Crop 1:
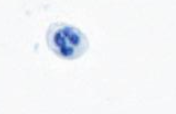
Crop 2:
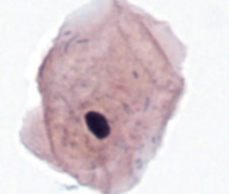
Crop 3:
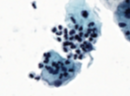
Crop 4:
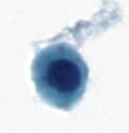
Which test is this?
Pap test, light microscopy.
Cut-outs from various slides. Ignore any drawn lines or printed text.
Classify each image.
Crop 1: polymorphonuclear neutrophil(s)
Crop 2: superficial squamous cell(s)
Crop 3: polymorphonuclear neutrophil(s)
Crop 4: parabasal cell(s)